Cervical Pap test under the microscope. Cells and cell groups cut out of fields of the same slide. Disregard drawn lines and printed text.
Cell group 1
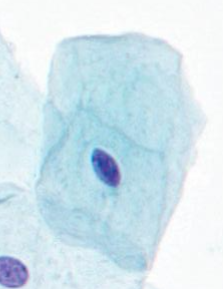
Finding: intermediate squamous cell(s)
Category: normal cellular component
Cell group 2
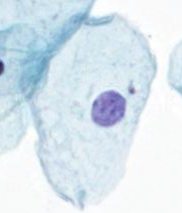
Finding: intermediate squamous cell(s)
Category: normal cellular component
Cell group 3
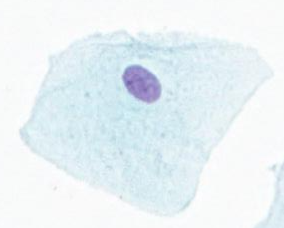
Finding: intermediate squamous cell(s)
Category: normal cellular component
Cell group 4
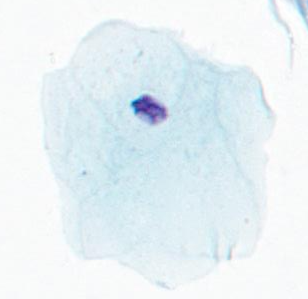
Finding: intermediate squamous cell(s)
Category: normal cellular component
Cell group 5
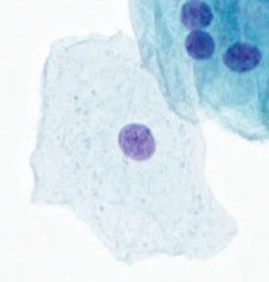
Finding: intermediate squamous cell(s)
Category: normal cellular component